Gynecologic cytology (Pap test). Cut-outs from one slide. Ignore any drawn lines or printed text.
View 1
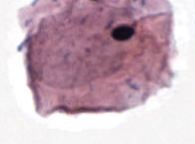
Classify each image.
Seen here: superficial squamous cell(s) (category: normal cellular component).
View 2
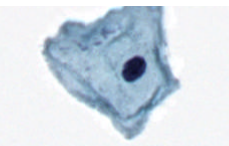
Superficial squamous cell(s).
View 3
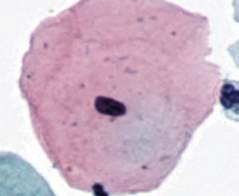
Read as superficial squamous cell(s).
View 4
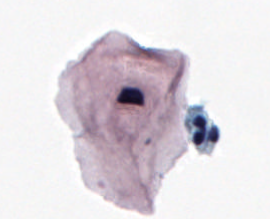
The finding here is superficial squamous cell(s).
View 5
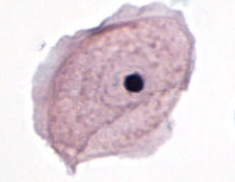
Superficial squamous cell(s). Category: normal cellular component.
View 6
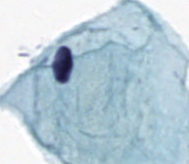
Superficial squamous cell(s).